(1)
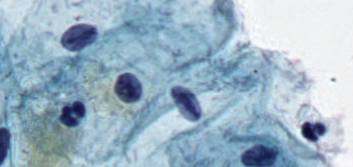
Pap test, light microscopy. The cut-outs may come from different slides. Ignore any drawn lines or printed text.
Finding: intermediate squamous cell(s)
Category: normal cellular component
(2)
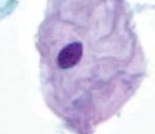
Finding: superficial squamous cell(s)
Category: normal cellular component
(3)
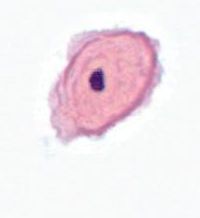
Finding: superficial squamous cell(s)
Category: normal cellular component